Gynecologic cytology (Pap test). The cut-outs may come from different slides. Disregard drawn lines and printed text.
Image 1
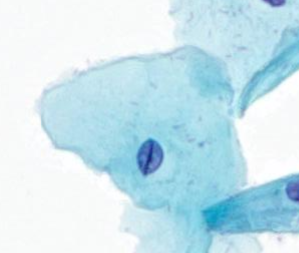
{"finding": "intermediate squamous cell(s)", "category": "normal cellular component"}
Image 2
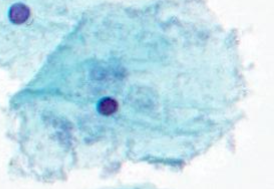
{"finding": "Gardnerella vaginalis", "category": "organism"}
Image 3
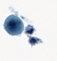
{"finding": "parabasal cell(s)", "category": "normal cellular component"}
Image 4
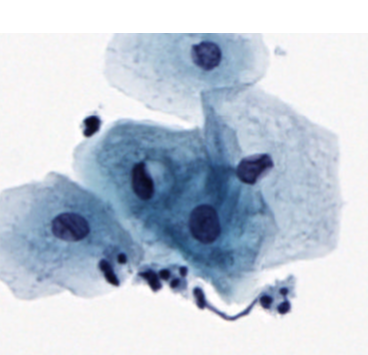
{"finding": "intermediate squamous cell(s)", "category": "normal cellular component"}
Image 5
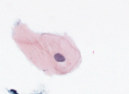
{"finding": "superficial squamous cell(s)", "category": "normal cellular component"}
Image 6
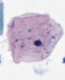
{"finding": "superficial squamous cell(s)", "category": "normal cellular component"}
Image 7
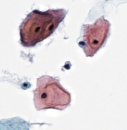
{"finding": "superficial squamous cell(s)", "category": "normal cellular component"}
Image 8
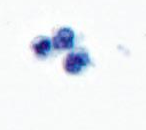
{"finding": "neutrophil(s)"}